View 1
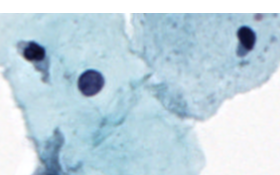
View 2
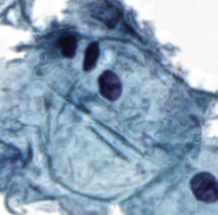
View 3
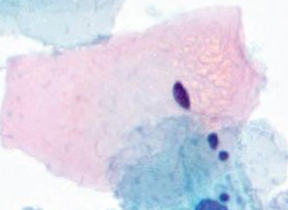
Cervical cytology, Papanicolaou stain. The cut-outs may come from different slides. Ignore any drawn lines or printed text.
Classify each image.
View 1: intermediate squamous cell(s)
View 2: superficial squamous cell(s)
View 3: superficial squamous cell(s)